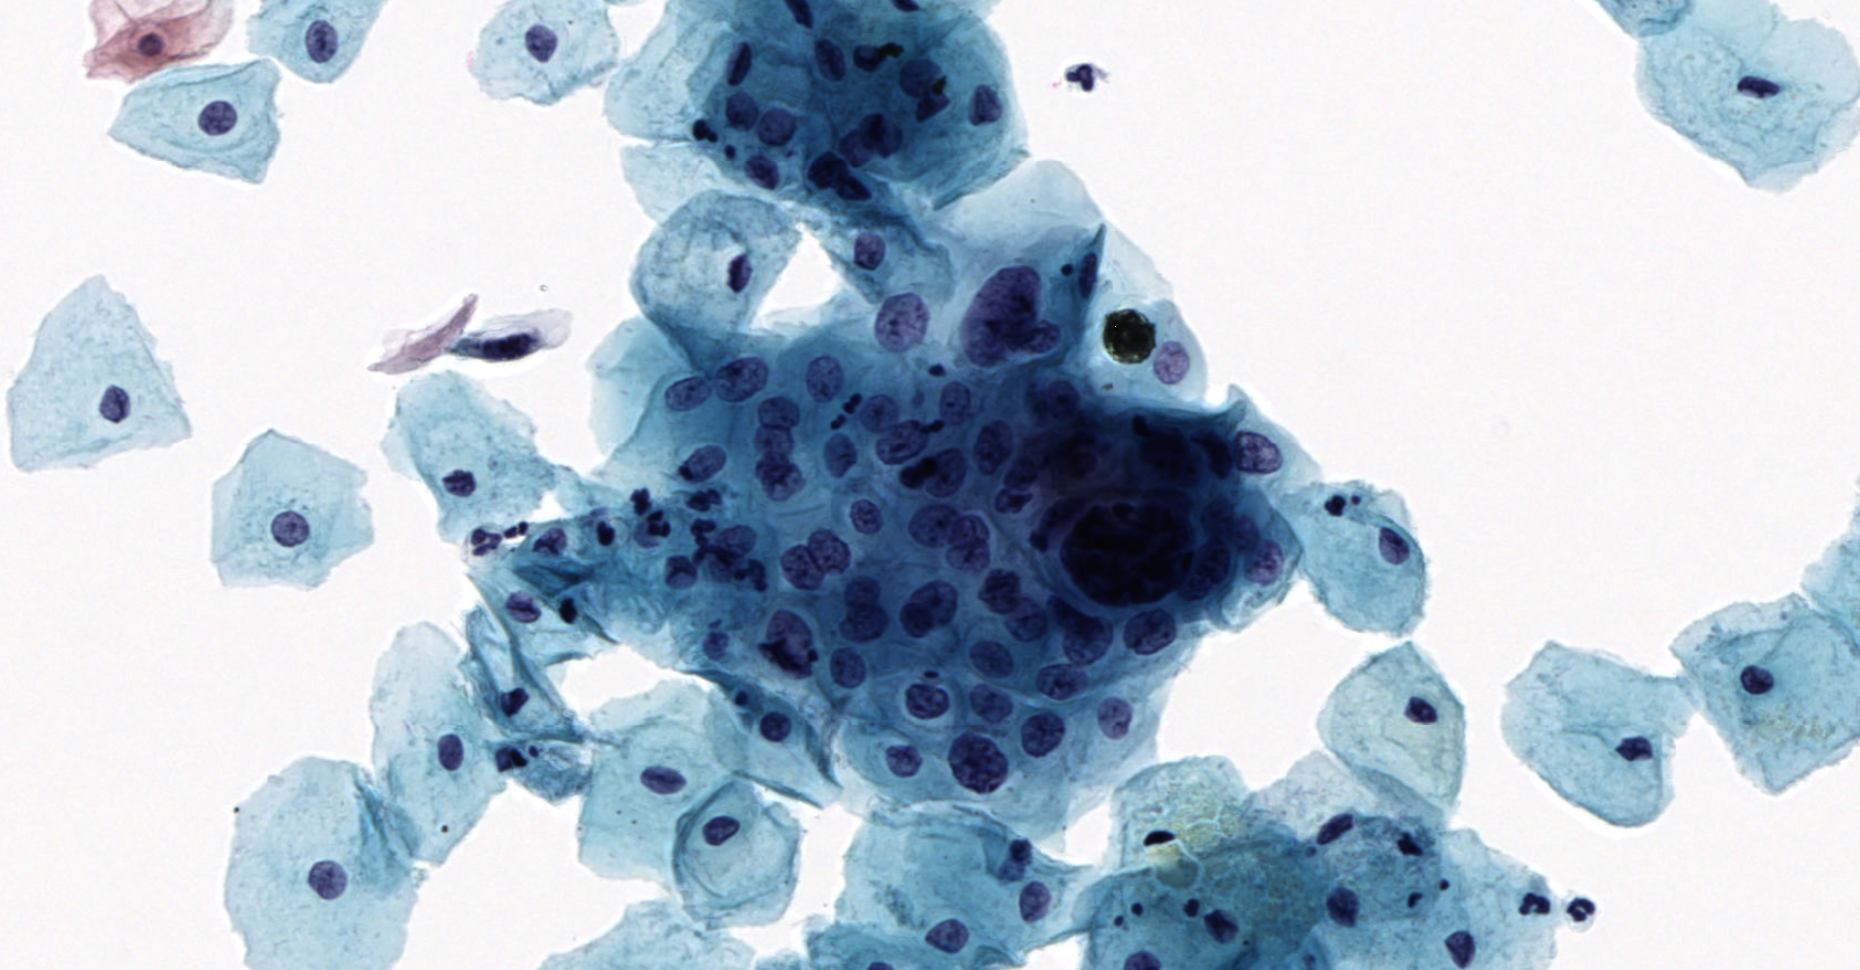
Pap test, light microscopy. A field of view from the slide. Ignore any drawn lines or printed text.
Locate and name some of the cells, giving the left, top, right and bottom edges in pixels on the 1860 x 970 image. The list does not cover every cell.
- left=194, top=403, right=433, bottom=611: intermediate squamous cell(s)
- left=537, top=208, right=1314, bottom=809: ASC-H
- left=1521, top=574, right=1860, bottom=840: intermediate squamous cell(s)